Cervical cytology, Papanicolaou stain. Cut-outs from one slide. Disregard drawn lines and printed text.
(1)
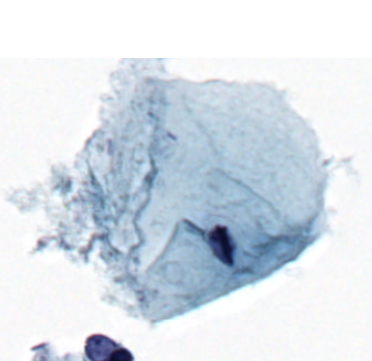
Superficial squamous cell(s).
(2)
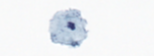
The finding here is superficial squamous cell(s).
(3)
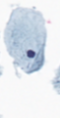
Intermediate squamous cell(s). Category: normal cellular component.